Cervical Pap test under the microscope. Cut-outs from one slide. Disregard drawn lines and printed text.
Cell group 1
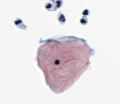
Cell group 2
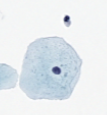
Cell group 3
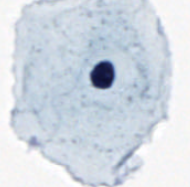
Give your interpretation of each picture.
Cell group 1: superficial squamous cell(s)
Cell group 2: superficial squamous cell(s)
Cell group 3: superficial squamous cell(s)